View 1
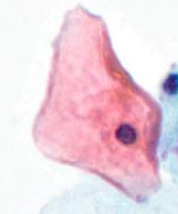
Pap test, light microscopy.
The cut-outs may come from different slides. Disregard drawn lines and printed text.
Finding: superficial squamous cell(s)
Category: normal cellular component
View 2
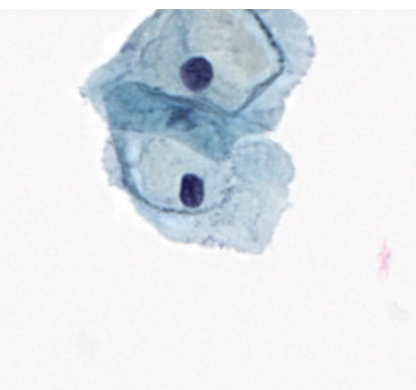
Finding: intermediate squamous cell(s)
Category: normal cellular component
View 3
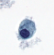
Finding: atypical squamous cells of undetermined significance (ASC-US)
Category: epithelial cell abnormality, squamous
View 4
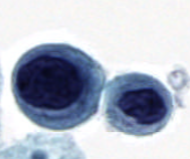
Finding: atypical squamous cells, cannot exclude HSIL (ASC-H)
Category: epithelial cell abnormality, squamous
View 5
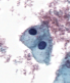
Finding: squamous metaplasia
Category: non-neoplastic finding